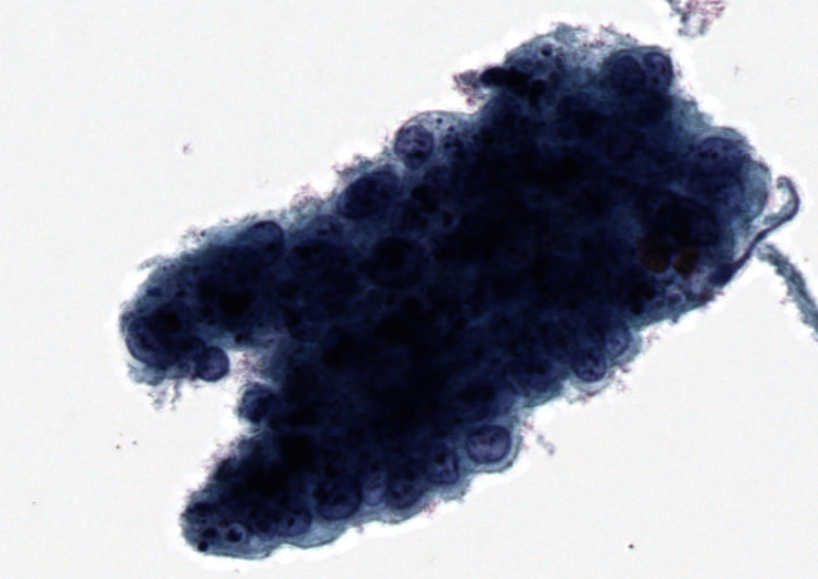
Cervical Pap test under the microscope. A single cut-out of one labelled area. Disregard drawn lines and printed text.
Finding: endometrial adenocarcinoma
Category: epithelial cell abnormality, glandular